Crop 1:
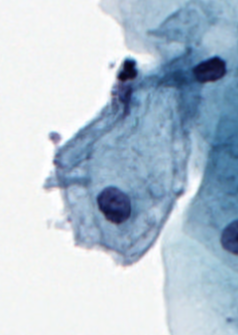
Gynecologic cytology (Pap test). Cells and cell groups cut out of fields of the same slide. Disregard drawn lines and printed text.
The finding here is intermediate squamous cell(s).
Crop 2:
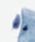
Seen here: Trichomonas vaginalis (category: organism).
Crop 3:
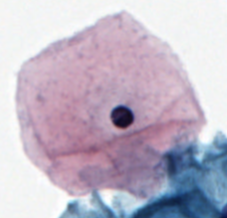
Seen here: superficial squamous cell(s) (category: normal cellular component).
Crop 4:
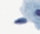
Trichomonas vaginalis.
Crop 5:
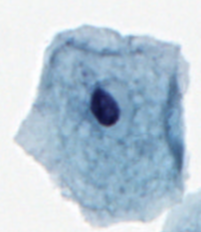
Seen here: intermediate squamous cell(s) (category: normal cellular component).
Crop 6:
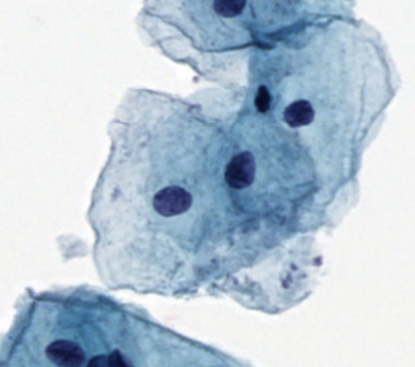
The finding here is intermediate squamous cell(s).
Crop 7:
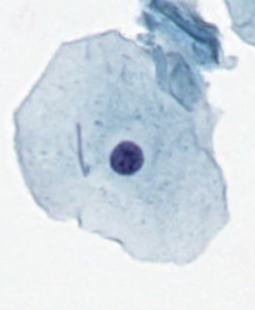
This shows superficial squamous cell(s).
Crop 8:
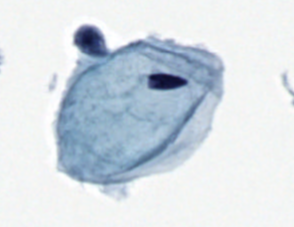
Intermediate squamous cell(s). Category: normal cellular component.